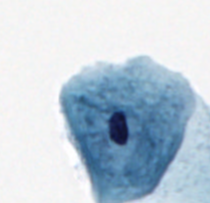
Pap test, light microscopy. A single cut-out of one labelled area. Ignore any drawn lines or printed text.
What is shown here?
Intermediate squamous cell(s). Category: normal cellular component.